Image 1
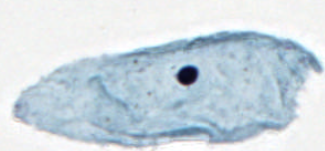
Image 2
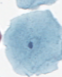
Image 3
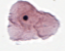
Cervical cytology, Papanicolaou stain.
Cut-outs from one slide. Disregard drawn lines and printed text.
Image 1: superficial squamous cell(s)
Image 2: superficial squamous cell(s)
Image 3: superficial squamous cell(s)